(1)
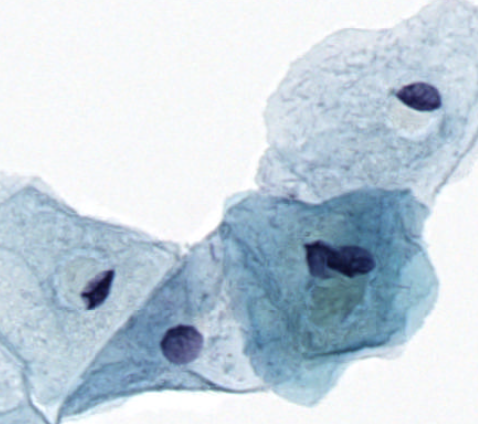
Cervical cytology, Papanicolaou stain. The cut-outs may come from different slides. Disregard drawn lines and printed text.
Interpretation: intermediate squamous cell(s).
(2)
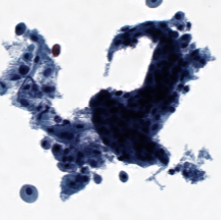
Seen here: parabasal cell(s) (category: normal cellular component).